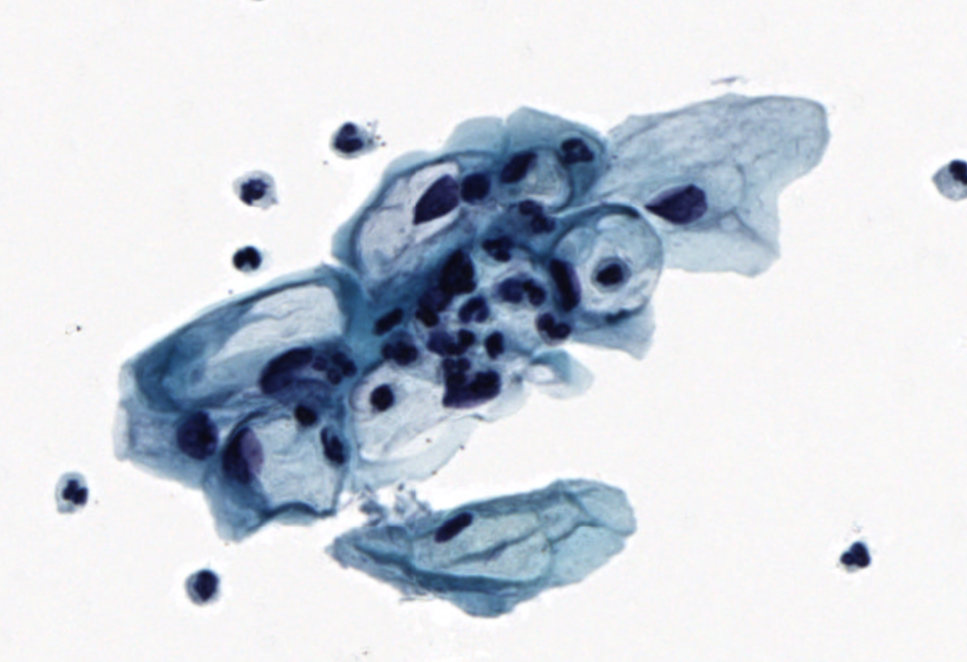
Pap test, light microscopy.
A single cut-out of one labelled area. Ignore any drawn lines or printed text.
Finding: low-grade squamous intraepithelial lesion (LSIL)
Category: epithelial cell abnormality, squamous